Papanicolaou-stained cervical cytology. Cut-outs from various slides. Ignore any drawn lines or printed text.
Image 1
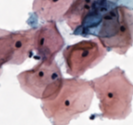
Interpretation: superficial squamous cell(s).
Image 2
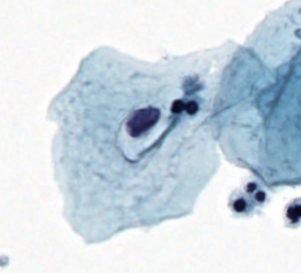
The finding here is squamous cell(s) with a perinuclear halo.
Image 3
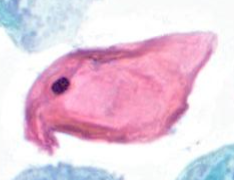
Superficial squamous cell(s).
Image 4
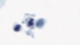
Seen here: Trichomonas vaginalis (category: organism).
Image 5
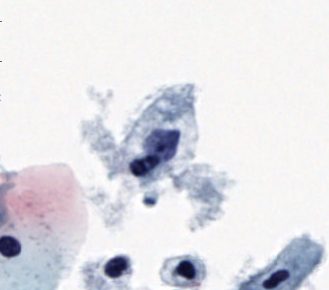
Seen here: Trichomonas vaginalis (category: organism).
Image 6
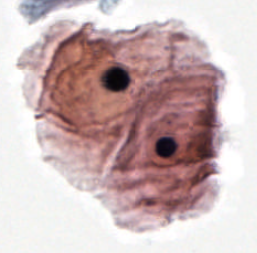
Superficial squamous cell(s).